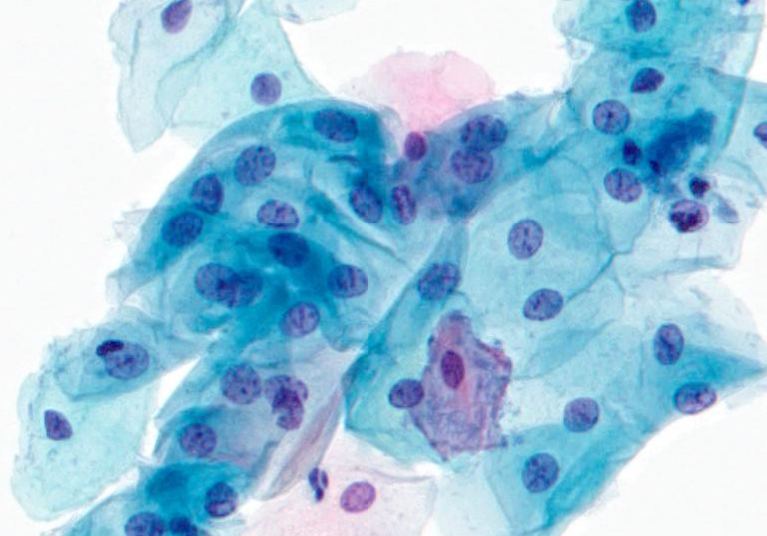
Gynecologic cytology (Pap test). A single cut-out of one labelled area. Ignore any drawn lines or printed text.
The finding here is intermediate squamous cell(s).